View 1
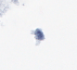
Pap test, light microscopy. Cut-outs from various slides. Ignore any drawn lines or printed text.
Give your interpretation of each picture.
Read as Trichomonas vaginalis.
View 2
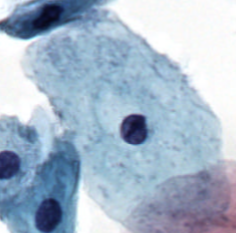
Superficial squamous cell(s). Category: normal cellular component.
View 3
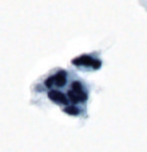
This shows neutrophil(s).
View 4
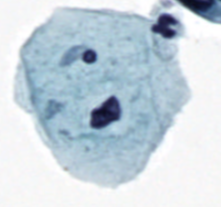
Interpretation: superficial squamous cell(s).
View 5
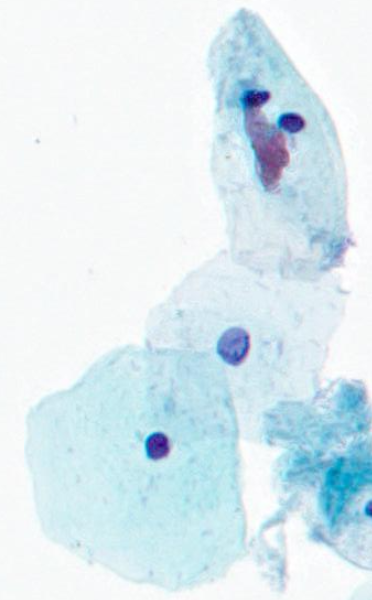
Intermediate squamous cell(s). Category: normal cellular component.
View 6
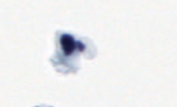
Interpretation: neutrophil(s).